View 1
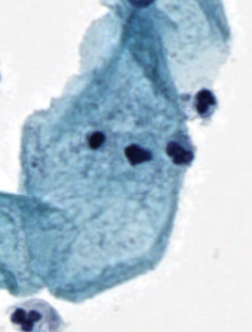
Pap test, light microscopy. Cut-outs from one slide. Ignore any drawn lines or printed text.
{"finding": "superficial squamous cell(s)", "category": "normal cellular component"}
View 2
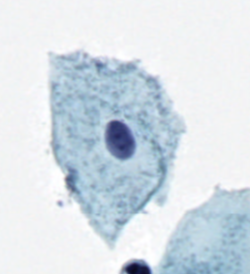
{"finding": "intermediate squamous cell(s)", "category": "normal cellular component"}
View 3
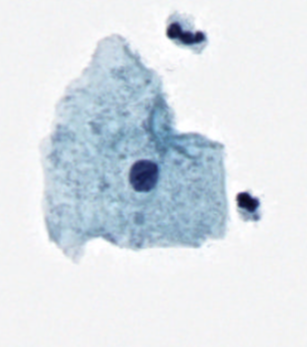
{"finding": "intermediate squamous cell(s)", "category": "normal cellular component"}